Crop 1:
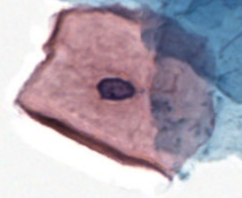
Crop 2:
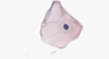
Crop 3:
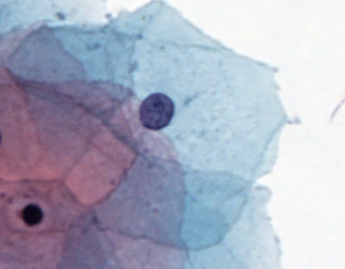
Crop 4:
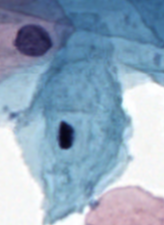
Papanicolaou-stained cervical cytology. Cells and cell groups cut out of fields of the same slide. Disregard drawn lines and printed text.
Crop 1: superficial squamous cell(s)
Crop 2: superficial squamous cell(s)
Crop 3: intermediate squamous cell(s)
Crop 4: superficial squamous cell(s)